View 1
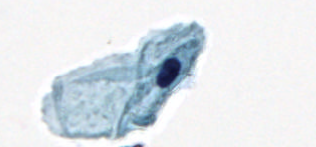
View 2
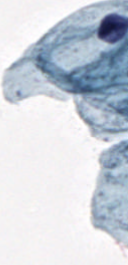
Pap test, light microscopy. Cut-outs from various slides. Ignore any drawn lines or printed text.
View 1: intermediate squamous cell(s)
View 2: intermediate squamous cell(s)